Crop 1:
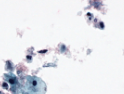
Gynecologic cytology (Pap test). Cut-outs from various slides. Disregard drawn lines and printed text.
Finding: Trichomonas vaginalis
Category: organism
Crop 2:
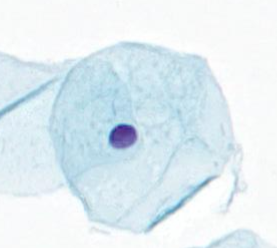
Finding: intermediate squamous cell(s)
Category: normal cellular component
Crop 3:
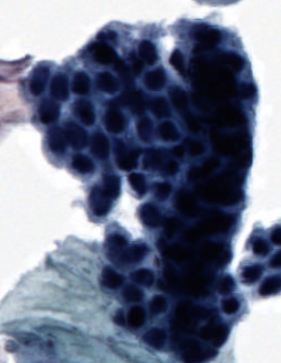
Finding: endocervical glandular cell(s)
Category: normal cellular component